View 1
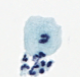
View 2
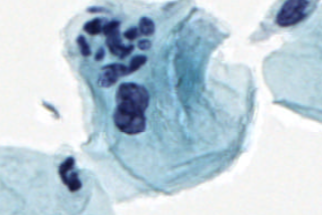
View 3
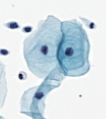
Pap test, light microscopy.
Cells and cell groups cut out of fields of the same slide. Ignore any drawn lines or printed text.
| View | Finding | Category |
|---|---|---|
| 1 | intermediate squamous cell(s) | normal cellular component |
| 2 | intermediate squamous cell(s) | normal cellular component |
| 3 | intermediate squamous cell(s) | normal cellular component |